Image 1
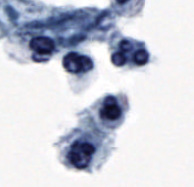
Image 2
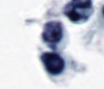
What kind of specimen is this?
Pap test, light microscopy.
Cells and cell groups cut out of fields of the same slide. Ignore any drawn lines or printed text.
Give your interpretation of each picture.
Image 1: neutrophil(s)
Image 2: neutrophil(s)